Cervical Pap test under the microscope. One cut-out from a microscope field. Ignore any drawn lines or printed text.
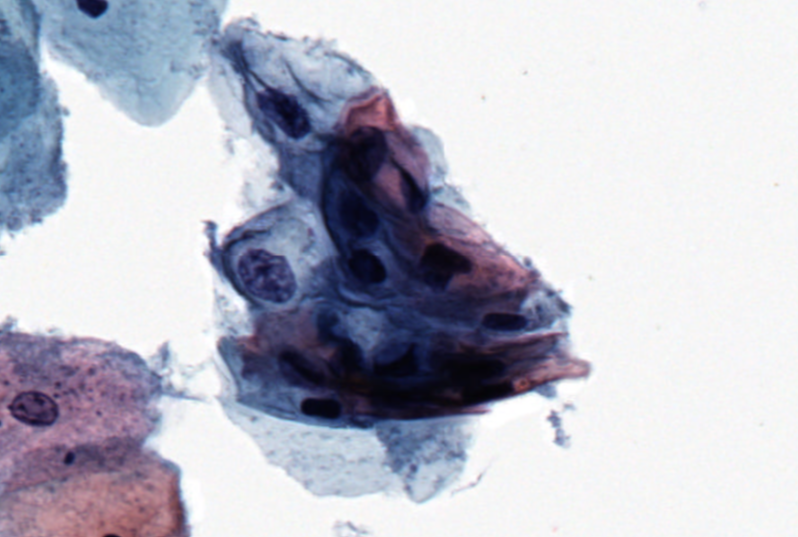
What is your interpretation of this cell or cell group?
Read as LSIL.